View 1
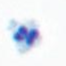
Gynecologic cytology (Pap test).
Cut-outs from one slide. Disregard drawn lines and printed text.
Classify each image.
This shows neutrophil(s).
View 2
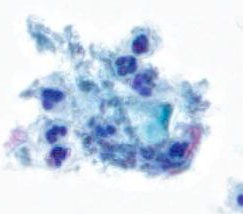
Neutrophil(s).
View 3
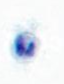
Interpretation: neutrophil(s).
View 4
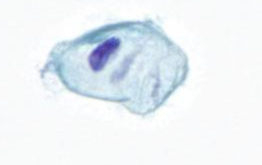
This shows squamous cell(s) with a perinuclear halo.
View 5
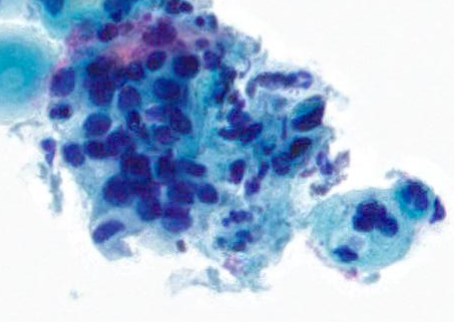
Interpretation: ASC-H.
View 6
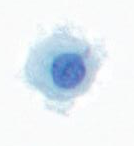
Parabasal cell(s). Category: normal cellular component.